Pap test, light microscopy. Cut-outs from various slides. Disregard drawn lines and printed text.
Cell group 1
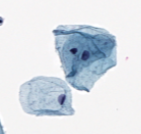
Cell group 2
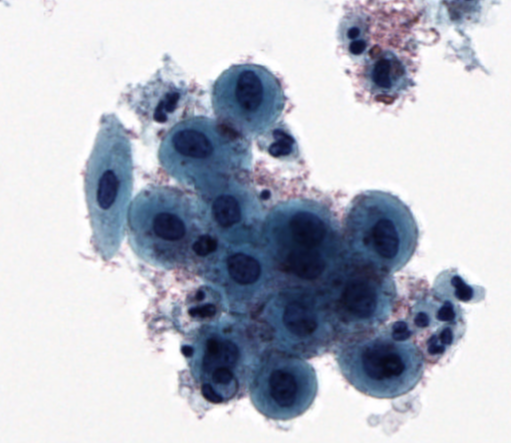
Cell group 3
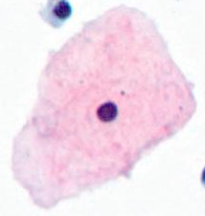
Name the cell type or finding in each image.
Cell group 1: intermediate squamous cell(s)
Cell group 2: parabasal cell(s)
Cell group 3: superficial squamous cell(s)